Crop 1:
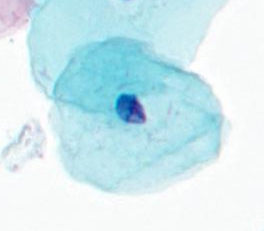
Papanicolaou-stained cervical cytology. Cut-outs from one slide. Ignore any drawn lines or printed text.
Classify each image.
The finding here is intermediate squamous cell(s).
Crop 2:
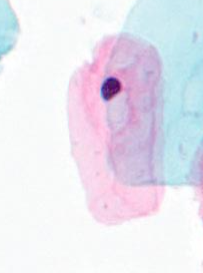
Superficial squamous cell(s). Category: normal cellular component.
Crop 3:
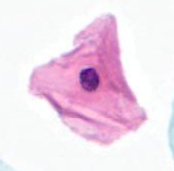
Read as superficial squamous cell(s).
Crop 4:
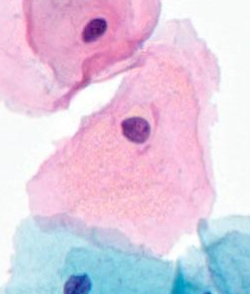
This shows intermediate squamous cell(s).
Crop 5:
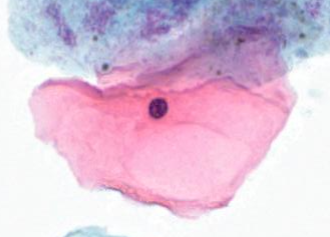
The finding here is superficial squamous cell(s).